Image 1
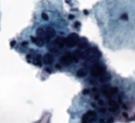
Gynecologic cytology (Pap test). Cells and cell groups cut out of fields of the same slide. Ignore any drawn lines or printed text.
Read as adenocarcinoma in situ.
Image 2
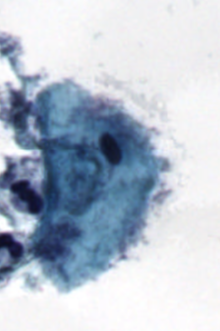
Seen here: superficial squamous cell(s) (category: normal cellular component).
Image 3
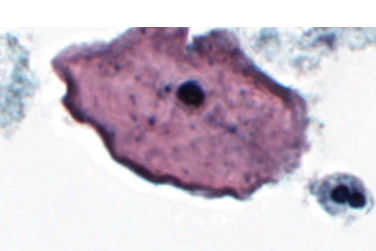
Seen here: superficial squamous cell(s) (category: normal cellular component).
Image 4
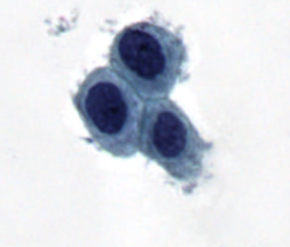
Interpretation: squamous metaplasia.
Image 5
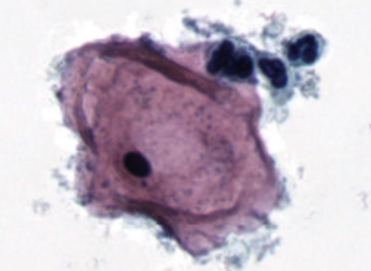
Seen here: superficial squamous cell(s) (category: normal cellular component).
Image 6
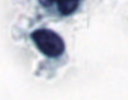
The finding here is lymphocyte(s).
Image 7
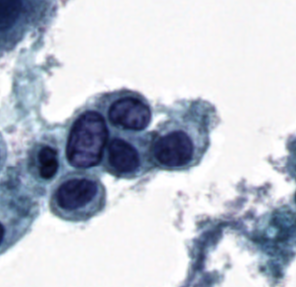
Read as atypical endocervical cells, favor neoplastic.
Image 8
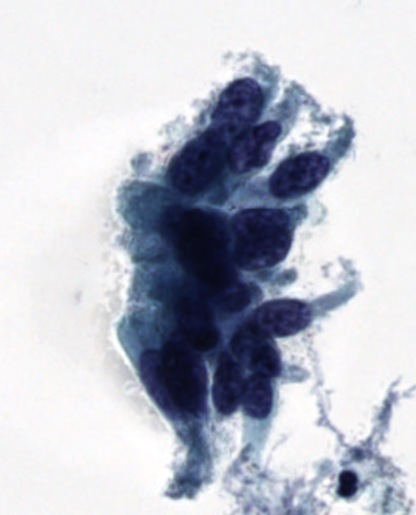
Interpretation: adenocarcinoma in situ.